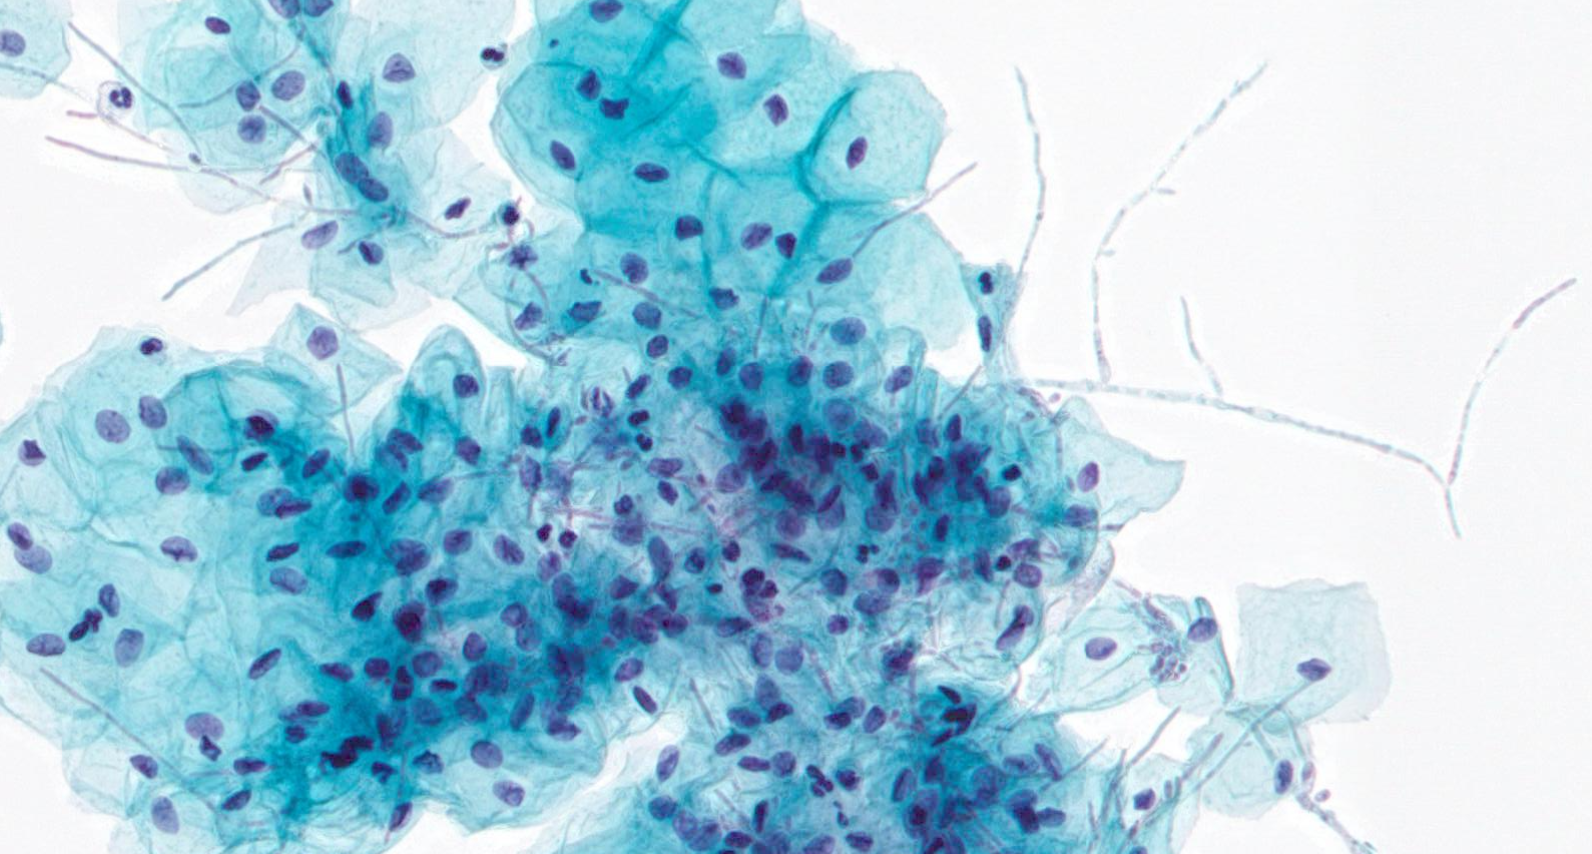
Cervical cytology, Papanicolaou stain.
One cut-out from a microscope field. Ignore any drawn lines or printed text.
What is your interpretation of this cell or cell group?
This shows fungal organisms morphologically consistent with Candida spp.